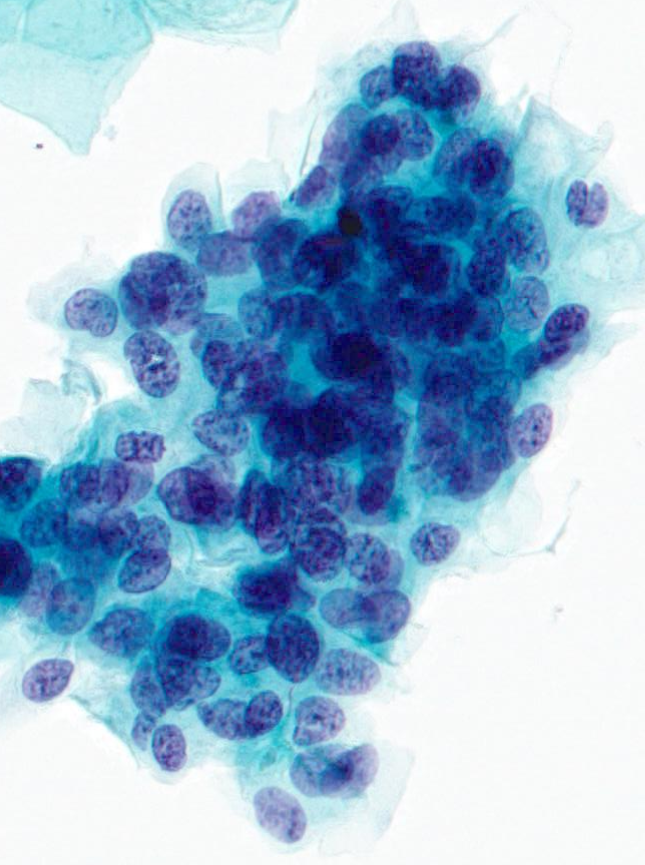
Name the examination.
Pap test, light microscopy.
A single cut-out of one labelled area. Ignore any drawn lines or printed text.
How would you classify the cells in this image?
Atypical squamous cells, cannot exclude HSIL (ASC-H).